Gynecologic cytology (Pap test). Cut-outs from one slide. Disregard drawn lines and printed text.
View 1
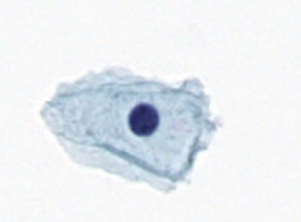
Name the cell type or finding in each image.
Intermediate squamous cell(s).
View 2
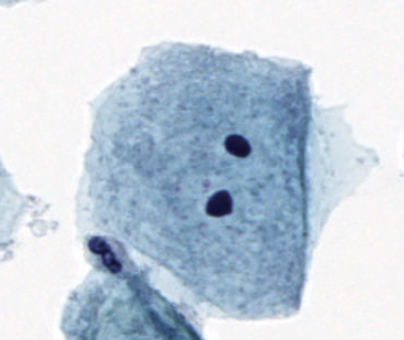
The finding here is superficial squamous cell(s).
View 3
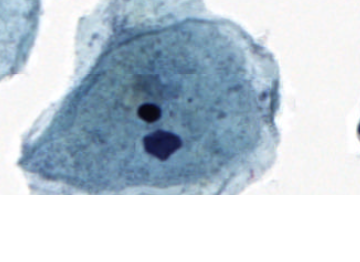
Read as superficial squamous cell(s).
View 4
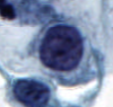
The finding here is atypical squamous cells, cannot exclude HSIL (ASC-H).
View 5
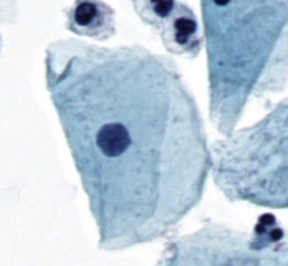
Read as intermediate squamous cell(s).
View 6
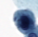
Interpretation: atypical squamous cells, cannot exclude HSIL (ASC-H).
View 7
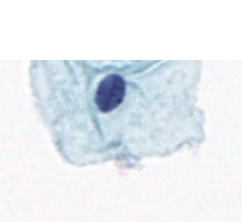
Seen here: intermediate squamous cell(s) (category: normal cellular component).
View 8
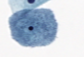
Shift in flora suggestive of bacterial vaginosis. Category: organism.